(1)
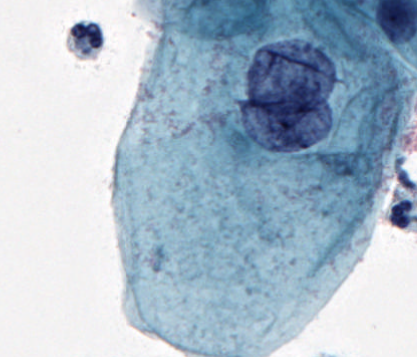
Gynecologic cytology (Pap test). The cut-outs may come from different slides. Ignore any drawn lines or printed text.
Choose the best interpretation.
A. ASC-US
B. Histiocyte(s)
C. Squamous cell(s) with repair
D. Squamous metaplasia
A. ASC-US
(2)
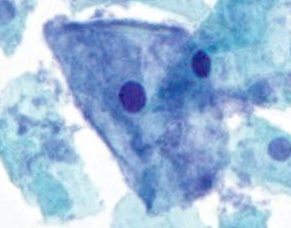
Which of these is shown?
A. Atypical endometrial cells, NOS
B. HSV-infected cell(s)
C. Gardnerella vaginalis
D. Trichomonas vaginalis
C. Gardnerella vaginalis